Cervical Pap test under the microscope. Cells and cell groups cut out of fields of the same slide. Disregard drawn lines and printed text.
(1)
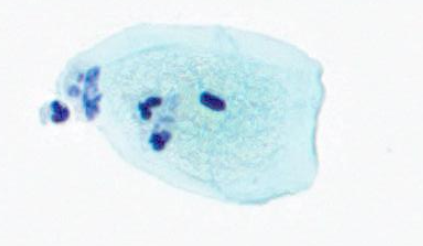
Superficial squamous cell(s).
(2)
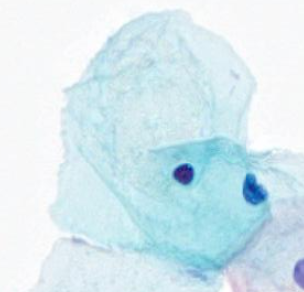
The finding here is superficial squamous cell(s).
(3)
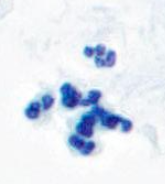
The finding here is polymorphonuclear neutrophil(s).
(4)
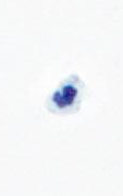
Interpretation: polymorphonuclear neutrophil(s).
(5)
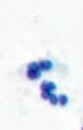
Interpretation: polymorphonuclear neutrophil(s).
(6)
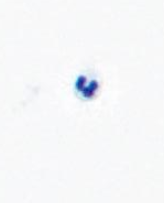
Polymorphonuclear neutrophil(s).
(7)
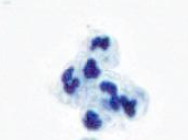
Interpretation: polymorphonuclear neutrophil(s).
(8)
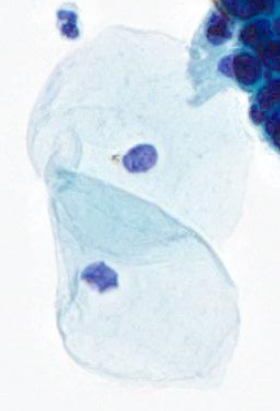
This shows intermediate squamous cell(s).